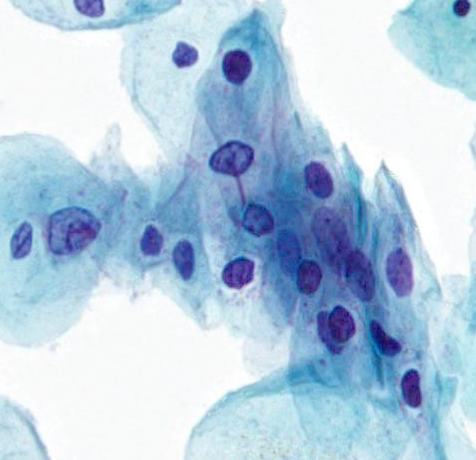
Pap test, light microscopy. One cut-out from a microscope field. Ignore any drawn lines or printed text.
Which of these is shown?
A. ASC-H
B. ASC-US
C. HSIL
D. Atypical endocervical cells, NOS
B. ASC-US